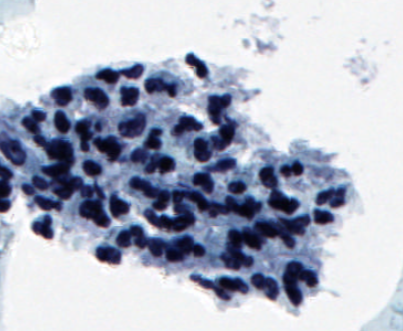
Pap test, light microscopy.
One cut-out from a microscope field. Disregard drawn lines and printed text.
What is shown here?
The finding here is polymorphonuclear neutrophil(s).